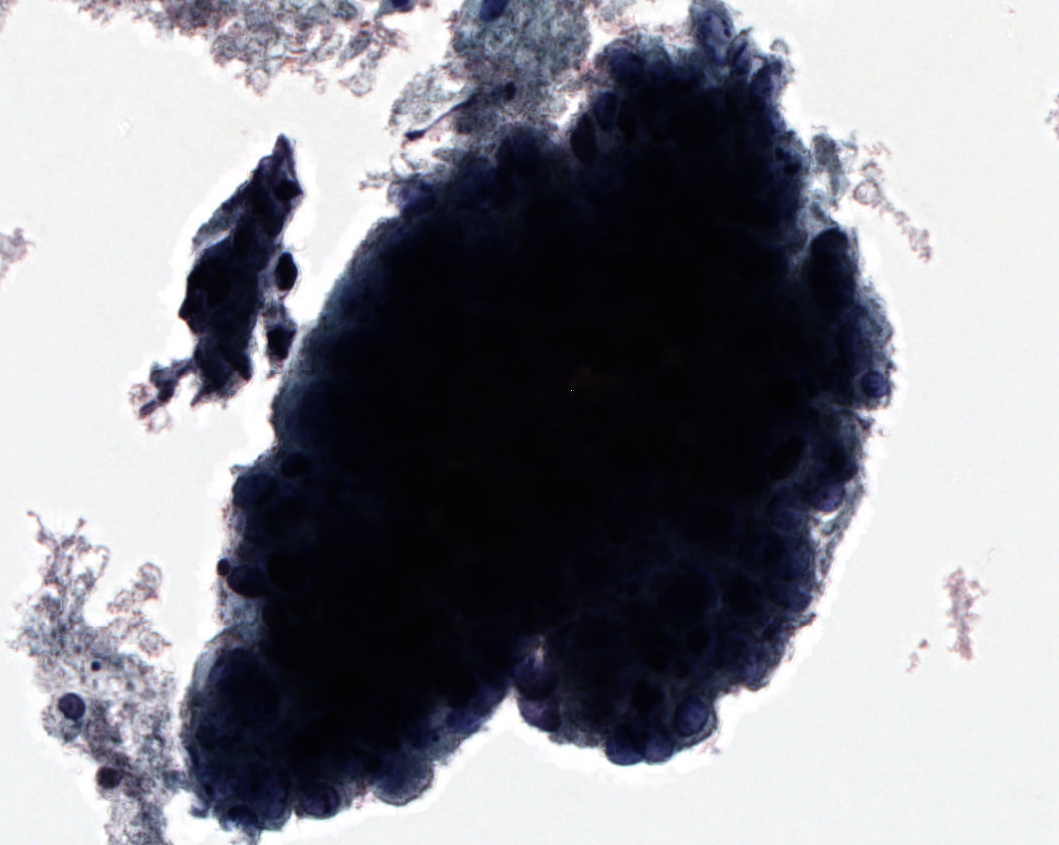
Gynecologic cytology (Pap test).
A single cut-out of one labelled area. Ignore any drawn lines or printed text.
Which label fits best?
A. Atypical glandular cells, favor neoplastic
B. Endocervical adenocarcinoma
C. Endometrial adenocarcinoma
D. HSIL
D. HSIL